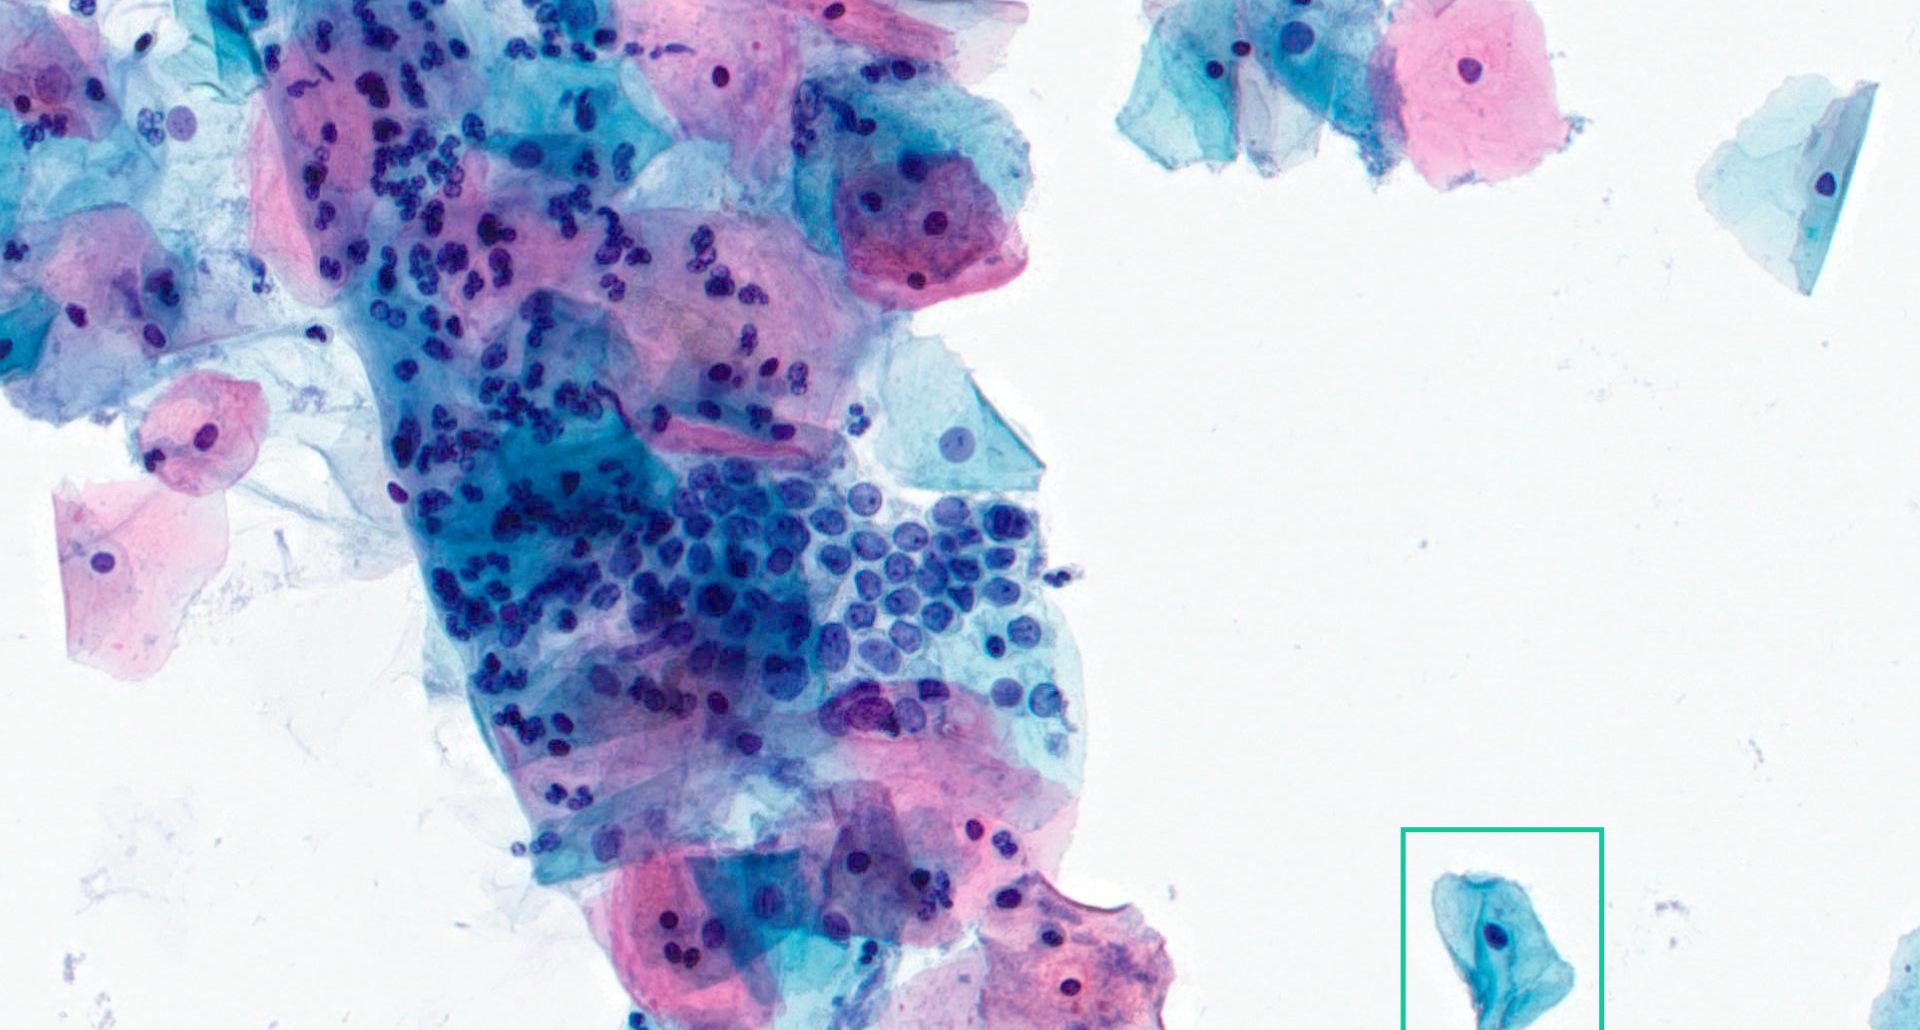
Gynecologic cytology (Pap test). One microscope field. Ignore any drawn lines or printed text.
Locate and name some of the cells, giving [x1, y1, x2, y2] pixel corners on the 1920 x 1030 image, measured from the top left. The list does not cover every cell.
- [27, 351, 284, 703]: superficial squamous cell(s)
- [577, 430, 1103, 742]: endocervical cell(s)
- [844, 315, 1058, 507]: intermediate squamous cell(s)
- [1403, 830, 1602, 1030]: intermediate squamous cell(s)
- [1672, 42, 1884, 295]: superficial squamous cell(s)